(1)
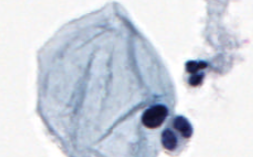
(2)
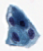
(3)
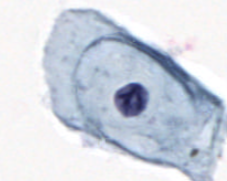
Cervical Pap test under the microscope.
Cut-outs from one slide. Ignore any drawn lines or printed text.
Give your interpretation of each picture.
Image 1: superficial squamous cell(s)
Image 2: ASC-H
Image 3: intermediate squamous cell(s)